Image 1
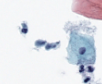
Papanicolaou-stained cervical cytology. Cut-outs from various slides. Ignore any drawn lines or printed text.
Seen here: Trichomonas vaginalis (category: organism).
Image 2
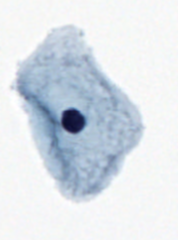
Intermediate squamous cell(s).
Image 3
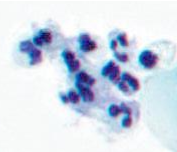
This shows neutrophil(s).
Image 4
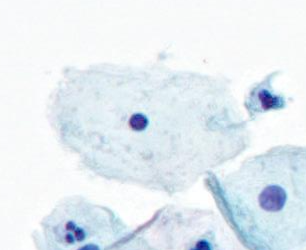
Superficial squamous cell(s).